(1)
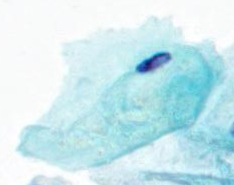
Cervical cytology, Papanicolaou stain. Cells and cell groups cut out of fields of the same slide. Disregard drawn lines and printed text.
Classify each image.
The finding here is intermediate squamous cell(s).
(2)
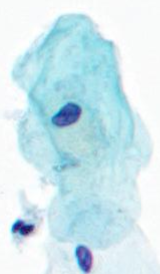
Intermediate squamous cell(s). Category: normal cellular component.
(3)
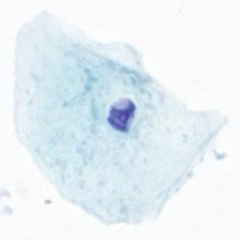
Read as intermediate squamous cell(s).
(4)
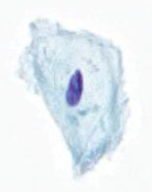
Interpretation: intermediate squamous cell(s).